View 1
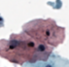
Pap test, light microscopy.
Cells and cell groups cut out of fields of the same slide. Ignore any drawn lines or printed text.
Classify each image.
The finding here is superficial squamous cell(s).
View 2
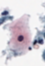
Superficial squamous cell(s). Category: normal cellular component.